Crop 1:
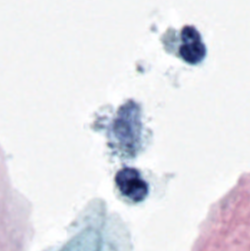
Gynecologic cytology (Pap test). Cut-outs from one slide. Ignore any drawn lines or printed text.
{"finding": "Trichomonas vaginalis", "category": "organism"}
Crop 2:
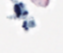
{"finding": "Trichomonas vaginalis", "category": "organism"}
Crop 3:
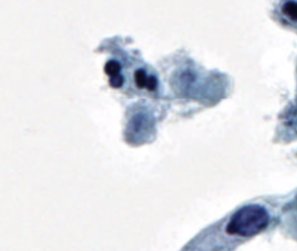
{"finding": "Trichomonas vaginalis", "category": "organism"}
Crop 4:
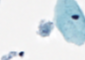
{"finding": "Trichomonas vaginalis", "category": "organism"}
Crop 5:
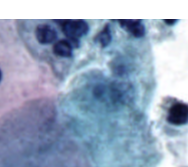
{"finding": "Trichomonas vaginalis", "category": "organism"}
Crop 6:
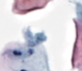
{"finding": "Trichomonas vaginalis", "category": "organism"}
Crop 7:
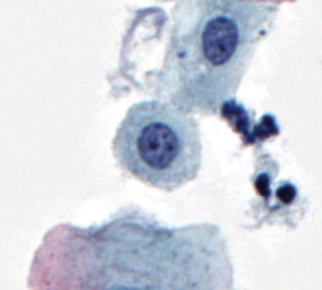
{"finding": "parabasal cell(s)", "category": "normal cellular component"}
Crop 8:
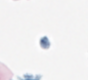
{"finding": "Trichomonas vaginalis", "category": "organism"}